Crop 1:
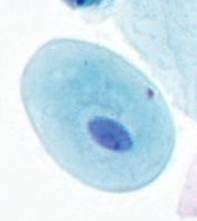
Cervical cytology, Papanicolaou stain.
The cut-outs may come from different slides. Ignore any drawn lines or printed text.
Finding: intermediate squamous cell(s)
Category: normal cellular component
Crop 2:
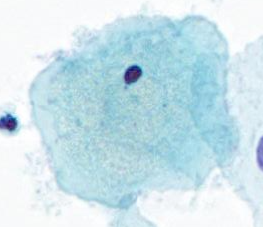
Finding: superficial squamous cell(s)
Category: normal cellular component